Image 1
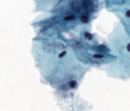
Gynecologic cytology (Pap test).
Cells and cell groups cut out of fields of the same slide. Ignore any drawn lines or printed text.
Finding: shift in flora suggestive of bacterial vaginosis
Category: organism
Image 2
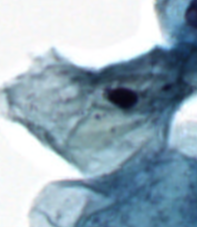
Finding: superficial squamous cell(s)
Category: normal cellular component
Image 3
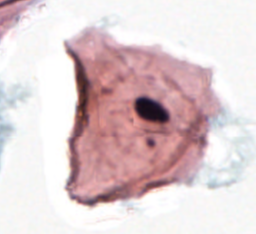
Finding: superficial squamous cell(s)
Category: normal cellular component